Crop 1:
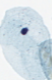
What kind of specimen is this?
Cervical Pap test under the microscope.
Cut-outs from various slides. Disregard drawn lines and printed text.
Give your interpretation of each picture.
Seen here: superficial squamous cell(s) (category: normal cellular component).
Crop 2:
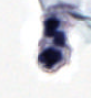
This shows polymorphonuclear neutrophil(s).
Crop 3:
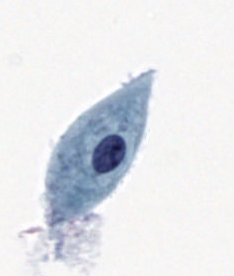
Seen here: squamous metaplasia (category: non-neoplastic finding).
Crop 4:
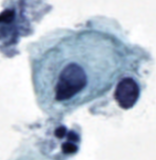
Read as intermediate squamous cell(s).